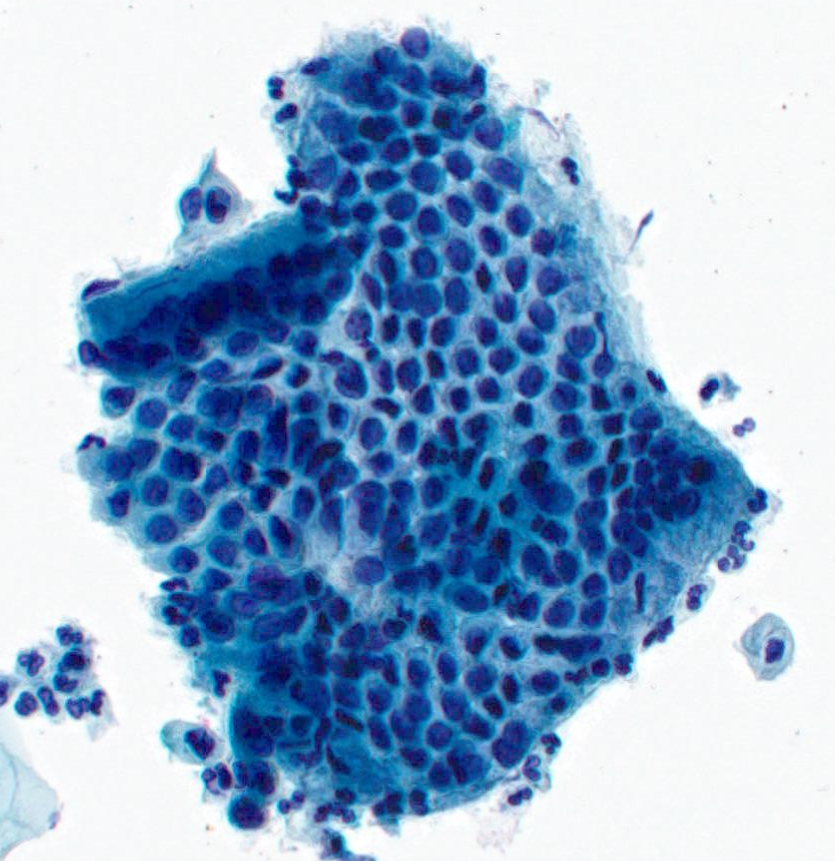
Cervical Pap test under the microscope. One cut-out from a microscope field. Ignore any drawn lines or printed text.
Finding: endocervical cell(s)
Category: normal cellular component